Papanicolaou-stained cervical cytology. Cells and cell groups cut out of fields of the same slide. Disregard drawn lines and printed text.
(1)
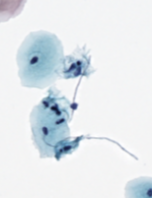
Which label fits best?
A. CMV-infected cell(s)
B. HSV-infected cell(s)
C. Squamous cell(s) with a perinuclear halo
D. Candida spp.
D. Candida spp.
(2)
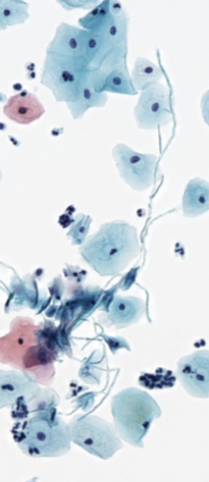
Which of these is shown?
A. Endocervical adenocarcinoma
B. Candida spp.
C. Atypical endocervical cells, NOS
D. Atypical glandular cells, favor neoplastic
B. Candida spp.
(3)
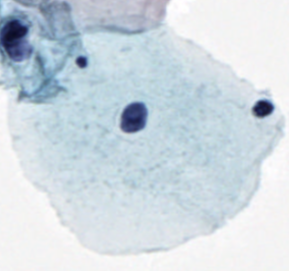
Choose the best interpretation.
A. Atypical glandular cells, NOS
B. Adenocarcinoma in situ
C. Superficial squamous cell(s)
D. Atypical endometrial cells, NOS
C. Superficial squamous cell(s)